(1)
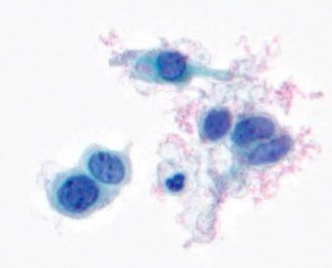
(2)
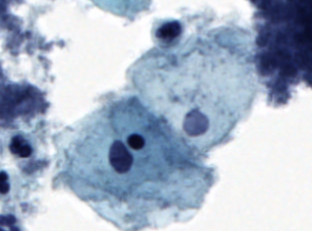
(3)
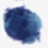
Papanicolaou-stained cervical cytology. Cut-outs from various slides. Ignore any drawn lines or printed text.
Image 1: HSIL
Image 2: intermediate squamous cell(s)
Image 3: Gardnerella vaginalis